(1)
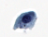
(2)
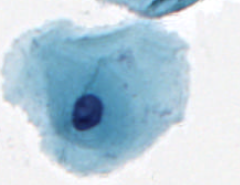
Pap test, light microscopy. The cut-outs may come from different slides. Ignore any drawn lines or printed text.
Image 1: low-grade squamous intraepithelial lesion (LSIL)
Image 2: intermediate squamous cell(s)